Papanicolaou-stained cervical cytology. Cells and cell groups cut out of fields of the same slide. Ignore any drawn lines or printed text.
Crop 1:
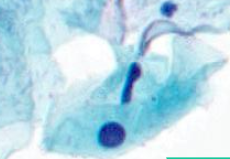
Interpretation: superficial squamous cell(s).
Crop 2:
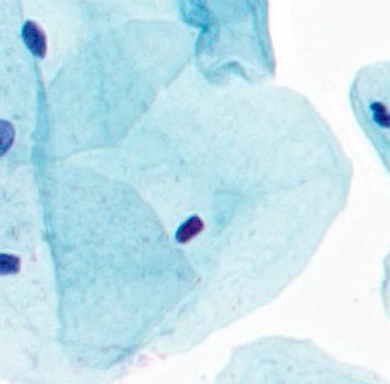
The finding here is superficial squamous cell(s).
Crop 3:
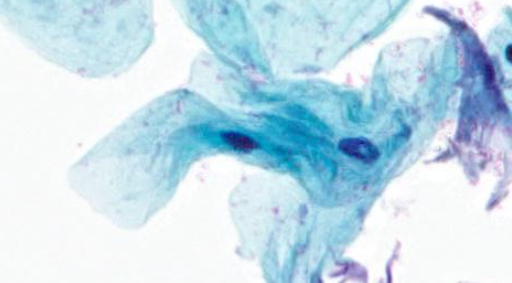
Interpretation: superficial squamous cell(s).
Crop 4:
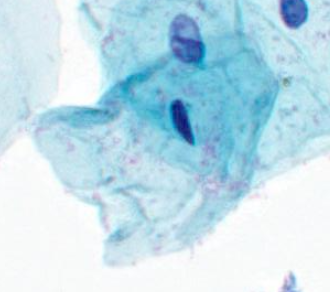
Seen here: superficial squamous cell(s) (category: normal cellular component).
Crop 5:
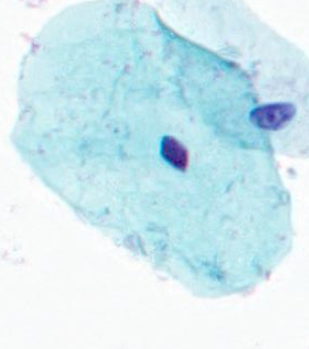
Interpretation: superficial squamous cell(s).
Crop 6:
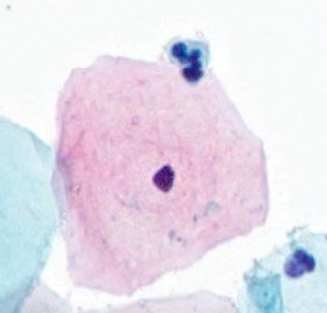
Interpretation: superficial squamous cell(s).
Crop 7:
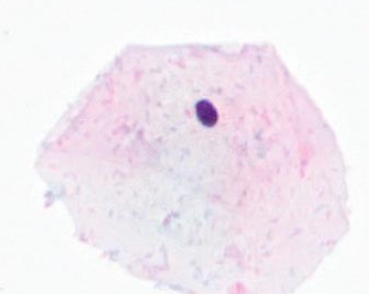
Interpretation: superficial squamous cell(s).
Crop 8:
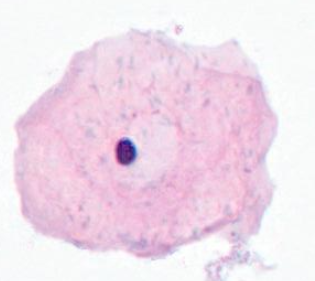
The finding here is superficial squamous cell(s).